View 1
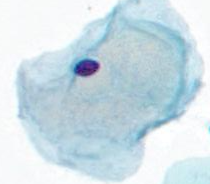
Cervical Pap test under the microscope.
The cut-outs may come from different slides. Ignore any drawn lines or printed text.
{"finding": "superficial squamous cell(s)", "category": "normal cellular component"}
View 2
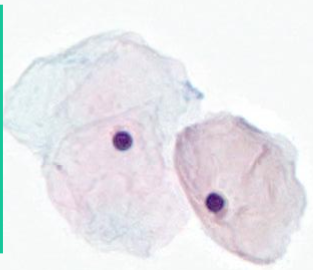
{"finding": "superficial squamous cell(s)", "category": "normal cellular component"}
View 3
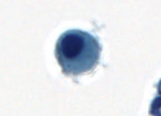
{"finding": "endocervical cell(s)", "category": "normal cellular component"}
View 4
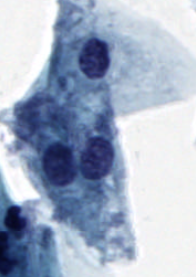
{"finding": "intermediate squamous cell(s)", "category": "normal cellular component"}
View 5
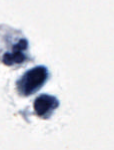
{"finding": "neutrophil(s)"}
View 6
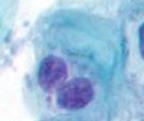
{"finding": "ASC-US", "category": "epithelial cell abnormality, squamous"}
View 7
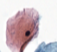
{"finding": "superficial squamous cell(s)", "category": "normal cellular component"}
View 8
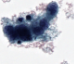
{"finding": "atypical glandular cells, NOS", "category": "epithelial cell abnormality, glandular"}